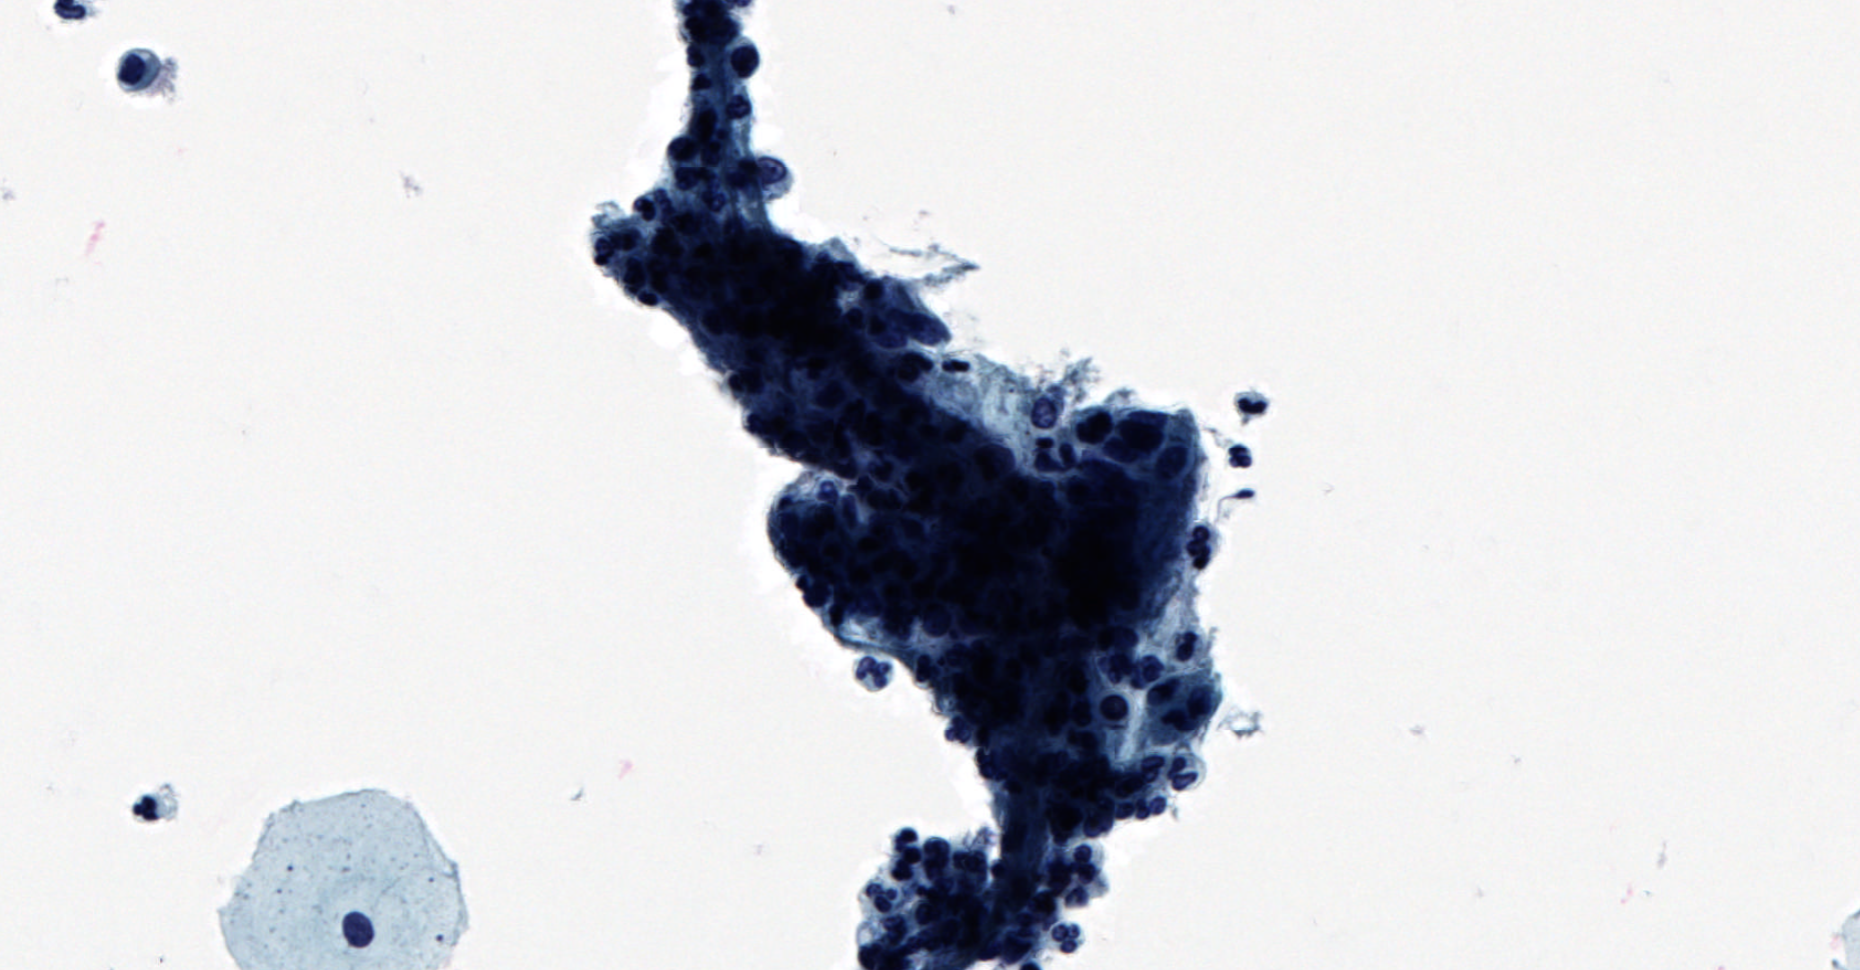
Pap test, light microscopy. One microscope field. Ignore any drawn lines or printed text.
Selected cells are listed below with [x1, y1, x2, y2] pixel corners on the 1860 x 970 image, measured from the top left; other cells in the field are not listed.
1. Neutrophil(s): [98, 769, 203, 859]
2. Intermediate squamous cell(s): [220, 779, 502, 970]
3. Neutrophil(s): [570, 18, 1464, 967]